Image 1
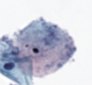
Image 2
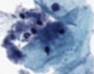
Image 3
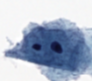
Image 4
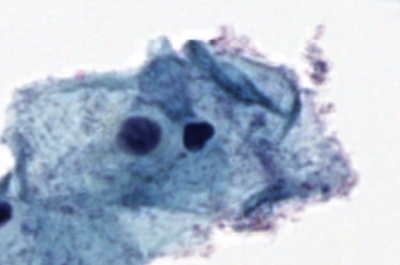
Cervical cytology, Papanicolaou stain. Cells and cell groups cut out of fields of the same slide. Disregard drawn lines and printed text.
Image 1: shift in flora suggestive of bacterial vaginosis
Image 2: shift in flora suggestive of bacterial vaginosis
Image 3: shift in flora suggestive of bacterial vaginosis
Image 4: shift in flora suggestive of bacterial vaginosis